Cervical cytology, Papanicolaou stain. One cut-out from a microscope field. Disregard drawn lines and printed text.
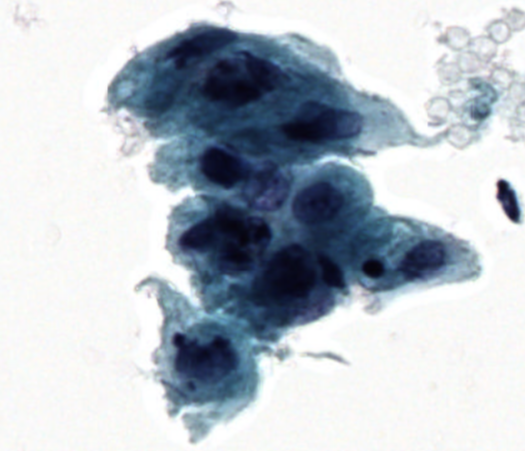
{"finding": "HSIL", "category": "epithelial cell abnormality, squamous"}